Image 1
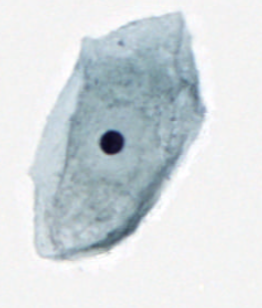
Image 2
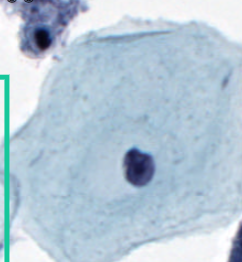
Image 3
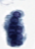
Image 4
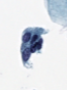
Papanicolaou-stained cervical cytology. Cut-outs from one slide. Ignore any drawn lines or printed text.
Image 1: superficial squamous cell(s)
Image 2: intermediate squamous cell(s)
Image 3: endocervical cell(s)
Image 4: endocervical cell(s)